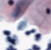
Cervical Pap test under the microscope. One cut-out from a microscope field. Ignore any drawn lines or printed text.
Finding: Trichomonas vaginalis
Category: organism